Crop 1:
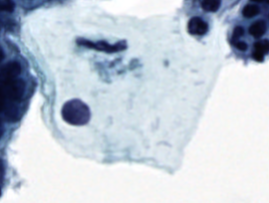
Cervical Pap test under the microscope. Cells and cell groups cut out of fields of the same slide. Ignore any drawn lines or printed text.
This shows intermediate squamous cell(s).
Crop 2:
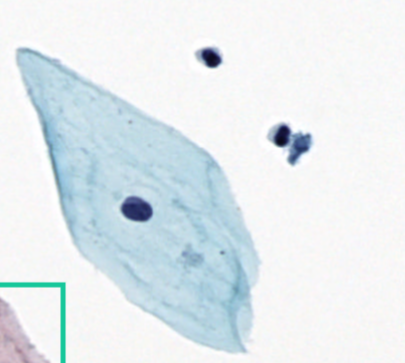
Interpretation: intermediate squamous cell(s).
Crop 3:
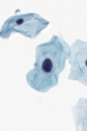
ASC-US.
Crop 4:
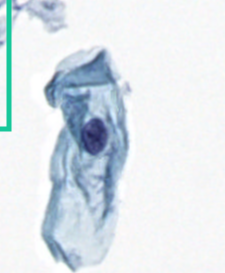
Intermediate squamous cell(s).
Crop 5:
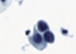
HSIL.
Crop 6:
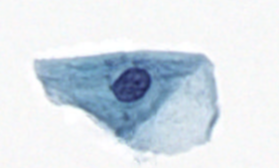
This shows intermediate squamous cell(s).